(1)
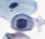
Cervical cytology, Papanicolaou stain.
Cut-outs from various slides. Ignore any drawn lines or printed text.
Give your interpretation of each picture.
Seen here: HSIL (category: epithelial cell abnormality, squamous).
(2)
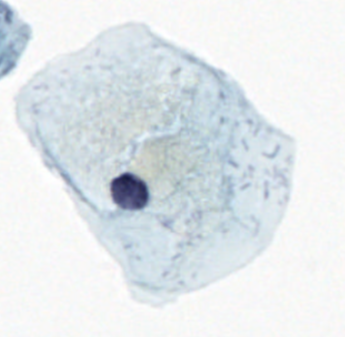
Interpretation: superficial squamous cell(s).
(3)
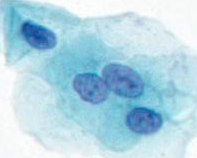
Read as intermediate squamous cell(s).
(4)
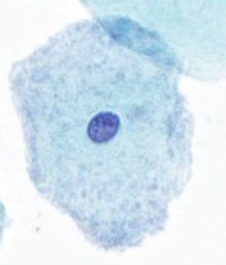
Read as intermediate squamous cell(s).
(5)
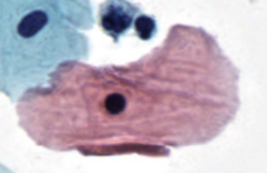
Read as superficial squamous cell(s).